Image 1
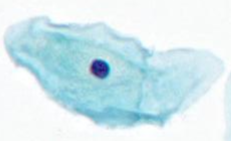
Papanicolaou-stained cervical cytology.
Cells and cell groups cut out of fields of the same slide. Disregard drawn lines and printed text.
{"finding": "superficial squamous cell(s)", "category": "normal cellular component"}
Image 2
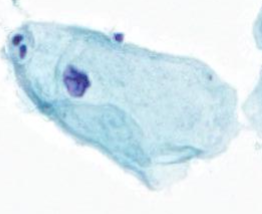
{"finding": "intermediate squamous cell(s)", "category": "normal cellular component"}
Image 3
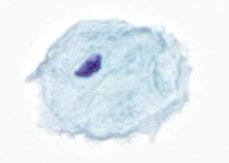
{"finding": "intermediate squamous cell(s)", "category": "normal cellular component"}
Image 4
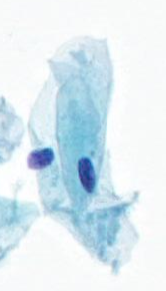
{"finding": "intermediate squamous cell(s)", "category": "normal cellular component"}